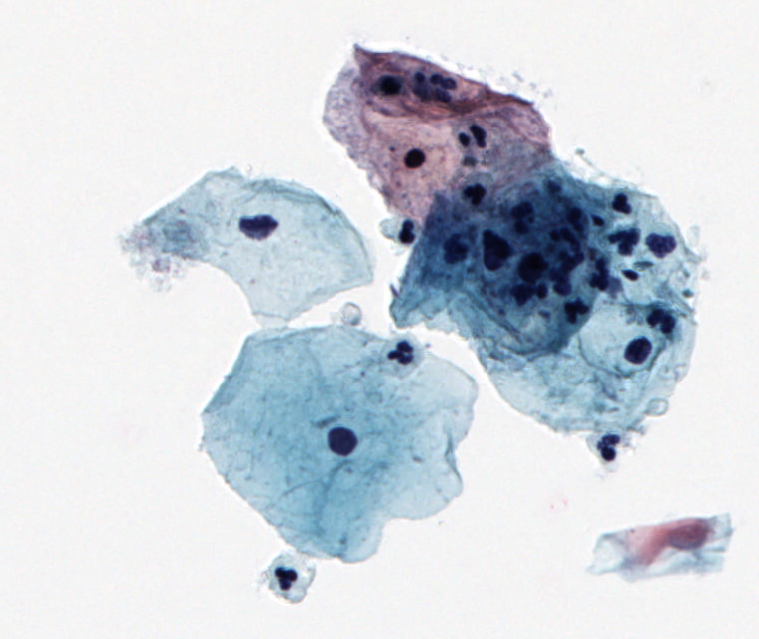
Pap test, light microscopy.
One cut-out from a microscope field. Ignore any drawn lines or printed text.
Intermediate squamous cell(s). Category: normal cellular component.